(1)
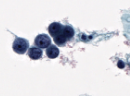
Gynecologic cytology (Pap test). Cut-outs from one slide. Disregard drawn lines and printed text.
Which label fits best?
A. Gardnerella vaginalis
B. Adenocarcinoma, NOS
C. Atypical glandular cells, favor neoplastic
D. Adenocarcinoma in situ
B. Adenocarcinoma, NOS
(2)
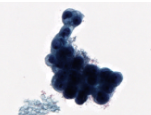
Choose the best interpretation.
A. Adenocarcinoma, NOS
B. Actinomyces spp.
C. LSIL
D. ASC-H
A. Adenocarcinoma, NOS